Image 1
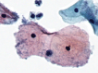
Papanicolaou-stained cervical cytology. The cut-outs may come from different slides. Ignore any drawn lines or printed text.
Finding: superficial squamous cell(s)
Category: normal cellular component
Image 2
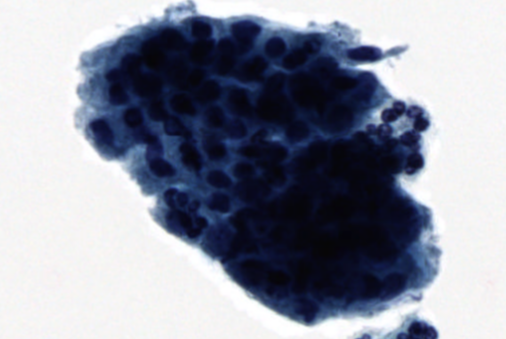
Finding: endocervical glandular cell(s)
Category: normal cellular component
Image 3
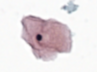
Finding: superficial squamous cell(s)
Category: normal cellular component
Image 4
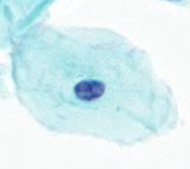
Finding: intermediate squamous cell(s)
Category: normal cellular component